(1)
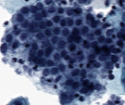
Gynecologic cytology (Pap test).
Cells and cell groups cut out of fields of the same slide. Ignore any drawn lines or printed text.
Endometrial cells.
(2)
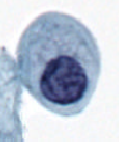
This shows ASC-H.
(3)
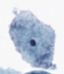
Seen here: shift in flora suggestive of bacterial vaginosis (category: organism).